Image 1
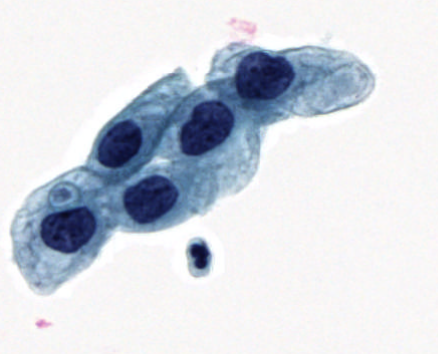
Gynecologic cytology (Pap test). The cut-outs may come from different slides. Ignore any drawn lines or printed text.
Finding: ASC-US
Category: epithelial cell abnormality, squamous
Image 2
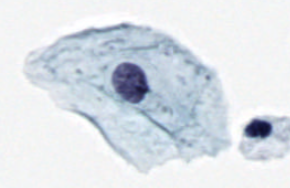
Finding: intermediate squamous cell(s)
Category: normal cellular component
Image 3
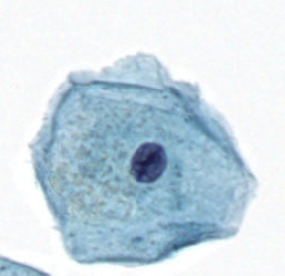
Finding: intermediate squamous cell(s)
Category: normal cellular component
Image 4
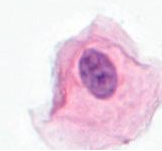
Finding: keratotic change
Category: non-neoplastic finding
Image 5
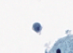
Finding: Trichomonas vaginalis
Category: organism